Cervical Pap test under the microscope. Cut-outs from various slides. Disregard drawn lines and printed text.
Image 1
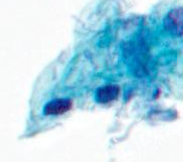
Seen here: superficial squamous cell(s) (category: normal cellular component).
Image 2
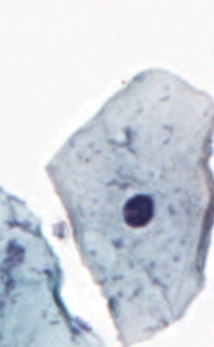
Read as superficial squamous cell(s).
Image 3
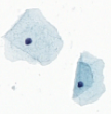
Interpretation: intermediate squamous cell(s).